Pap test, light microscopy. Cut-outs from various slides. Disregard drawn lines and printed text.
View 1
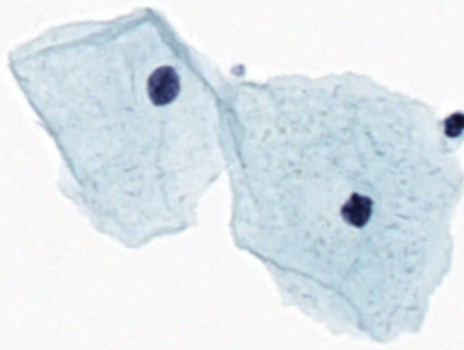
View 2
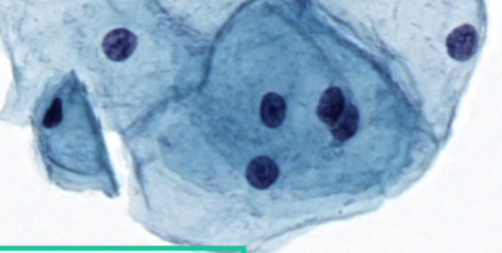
View 1: superficial squamous cell(s)
View 2: intermediate squamous cell(s)